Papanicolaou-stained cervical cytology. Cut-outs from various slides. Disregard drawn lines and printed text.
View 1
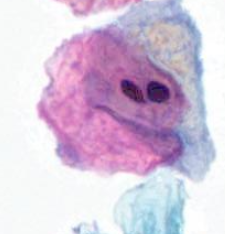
Superficial squamous cell(s). Category: normal cellular component.
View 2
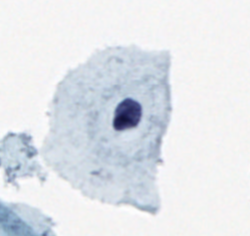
Seen here: superficial squamous cell(s) (category: normal cellular component).
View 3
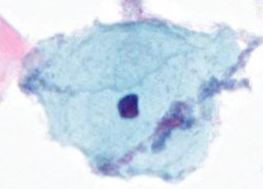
Read as superficial squamous cell(s).
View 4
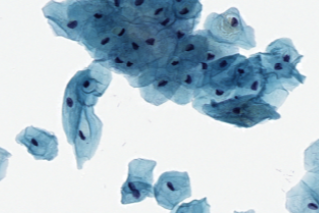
Intermediate squamous cell(s).
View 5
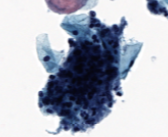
The finding here is polymorphonuclear neutrophil(s).
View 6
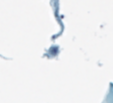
Interpretation: Trichomonas vaginalis.